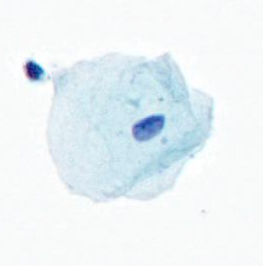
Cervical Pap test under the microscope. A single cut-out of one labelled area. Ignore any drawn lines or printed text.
Read as intermediate squamous cell(s).